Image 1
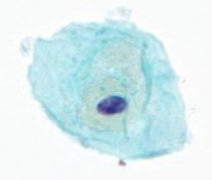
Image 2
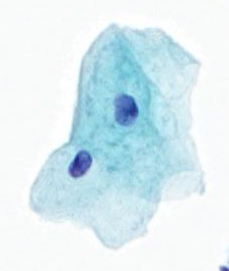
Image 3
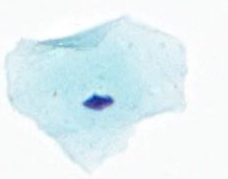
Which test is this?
Gynecologic cytology (Pap test).
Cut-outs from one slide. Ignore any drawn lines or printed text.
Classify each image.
Image 1: intermediate squamous cell(s)
Image 2: intermediate squamous cell(s)
Image 3: superficial squamous cell(s)